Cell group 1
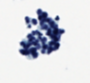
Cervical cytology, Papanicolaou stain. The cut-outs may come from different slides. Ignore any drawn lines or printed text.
{"finding": "neutrophil(s)"}
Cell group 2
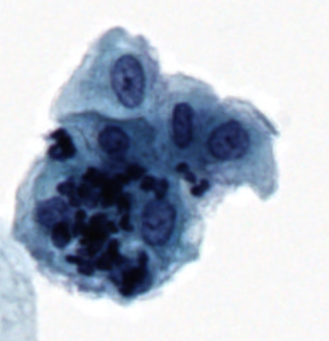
{"finding": "parabasal cell(s)", "category": "normal cellular component"}
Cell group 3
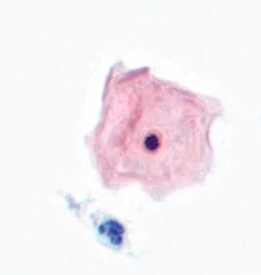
{"finding": "superficial squamous cell(s)", "category": "normal cellular component"}
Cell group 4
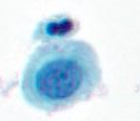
{"finding": "squamous metaplasia", "category": "non-neoplastic finding"}
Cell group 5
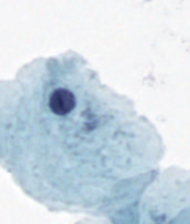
{"finding": "intermediate squamous cell(s)", "category": "normal cellular component"}
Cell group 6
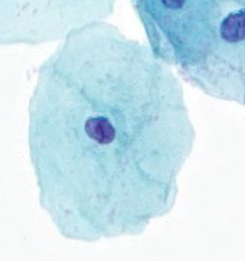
{"finding": "intermediate squamous cell(s)", "category": "normal cellular component"}
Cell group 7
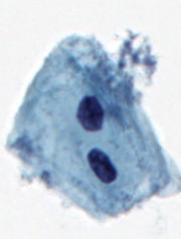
{"finding": "intermediate squamous cell(s)", "category": "normal cellular component"}
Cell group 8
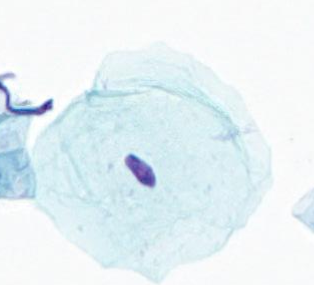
{"finding": "ASC-US", "category": "epithelial cell abnormality, squamous"}